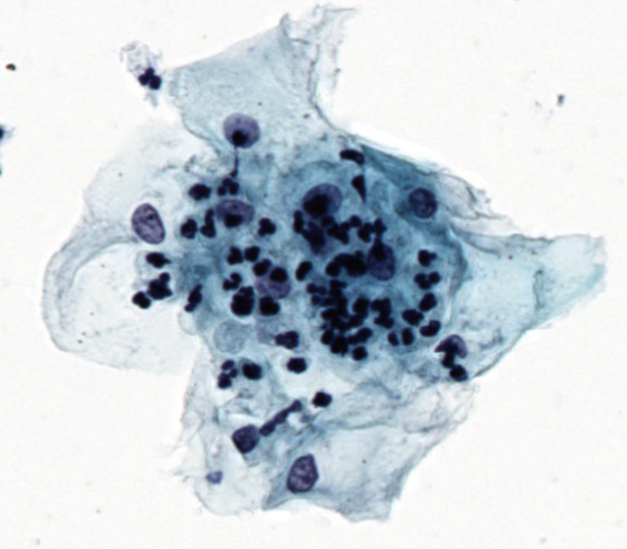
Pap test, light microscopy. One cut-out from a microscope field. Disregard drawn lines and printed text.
Polymorphonuclear neutrophil(s).